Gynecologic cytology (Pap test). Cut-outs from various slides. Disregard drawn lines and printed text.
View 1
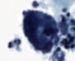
Finding: shift in flora suggestive of bacterial vaginosis
Category: organism
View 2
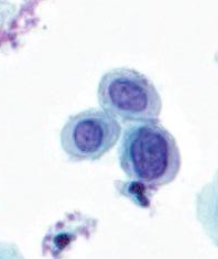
Finding: high-grade squamous intraepithelial lesion (HSIL)
Category: epithelial cell abnormality, squamous
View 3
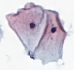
Finding: superficial squamous cell(s)
Category: normal cellular component
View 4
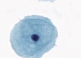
Finding: intermediate squamous cell(s)
Category: normal cellular component
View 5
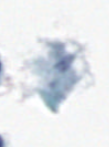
Finding: Trichomonas vaginalis
Category: organism